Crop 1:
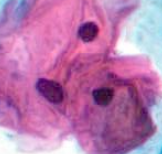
Cervical cytology, Papanicolaou stain.
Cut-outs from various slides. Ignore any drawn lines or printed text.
Interpretation: superficial squamous cell(s).
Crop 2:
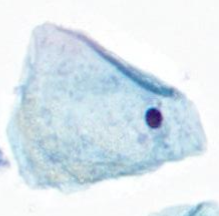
This shows superficial squamous cell(s).
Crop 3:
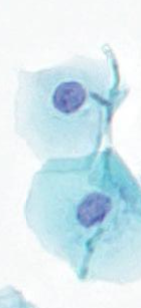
Candida spp. Category: organism.
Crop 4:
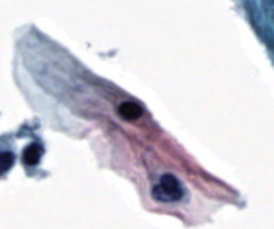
This shows superficial squamous cell(s).
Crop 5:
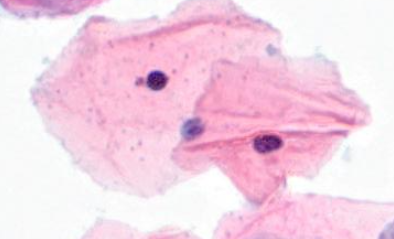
Superficial squamous cell(s). Category: normal cellular component.